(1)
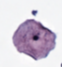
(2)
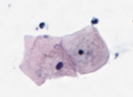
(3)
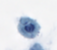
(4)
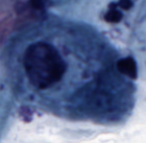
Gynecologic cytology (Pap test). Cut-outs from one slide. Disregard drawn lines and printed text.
Image 1: superficial squamous cell(s)
Image 2: superficial squamous cell(s)
Image 3: parabasal cell(s)
Image 4: atypical squamous cells of undetermined significance (ASC-US)